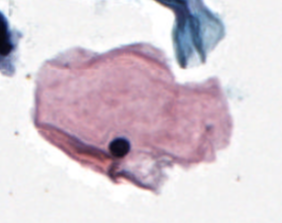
Cervical Pap test under the microscope.
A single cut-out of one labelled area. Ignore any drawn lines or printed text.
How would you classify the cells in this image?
Superficial squamous cell(s). Category: normal cellular component.